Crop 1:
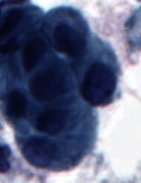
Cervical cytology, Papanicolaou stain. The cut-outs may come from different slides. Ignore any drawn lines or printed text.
Parabasal cell(s).
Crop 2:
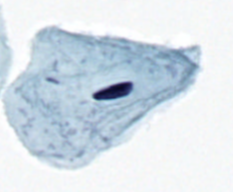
Superficial squamous cell(s). Category: normal cellular component.
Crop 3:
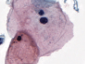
Seen here: superficial squamous cell(s) (category: normal cellular component).
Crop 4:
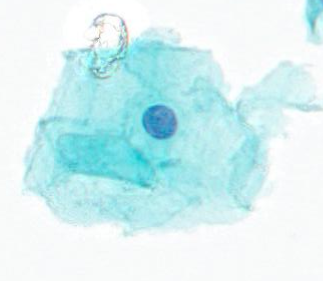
This shows intermediate squamous cell(s).
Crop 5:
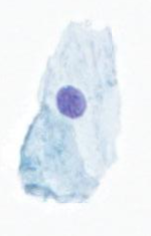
The finding here is intermediate squamous cell(s).
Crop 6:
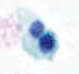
The finding here is neutrophil(s).